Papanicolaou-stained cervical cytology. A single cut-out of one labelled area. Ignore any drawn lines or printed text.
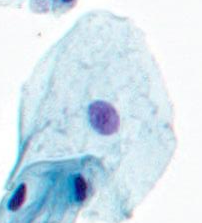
Intermediate squamous cell(s).